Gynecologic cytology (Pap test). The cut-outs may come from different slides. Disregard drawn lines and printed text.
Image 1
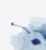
Finding: fungal organisms morphologically consistent with Candida spp.
Category: organism
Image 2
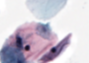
Finding: Trichomonas vaginalis
Category: organism
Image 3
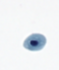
Finding: squamous metaplasia
Category: non-neoplastic finding
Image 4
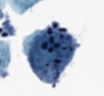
Finding: Gardnerella vaginalis (shift in flora suggestive of bacterial vaginosis)
Category: organism
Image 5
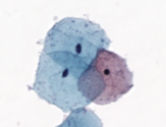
Finding: intermediate squamous cell(s)
Category: normal cellular component
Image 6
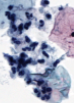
Finding: neutrophil(s)
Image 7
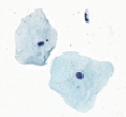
Finding: superficial squamous cell(s)
Category: normal cellular component
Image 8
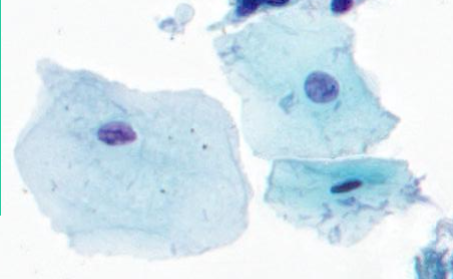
Finding: intermediate squamous cell(s)
Category: normal cellular component